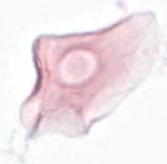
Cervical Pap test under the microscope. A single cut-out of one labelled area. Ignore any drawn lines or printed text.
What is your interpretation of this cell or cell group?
The finding here is keratotic change.